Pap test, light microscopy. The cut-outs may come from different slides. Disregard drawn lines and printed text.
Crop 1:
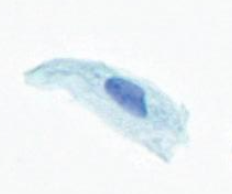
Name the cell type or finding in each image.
This shows squamous metaplasia.
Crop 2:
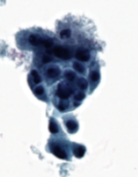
The finding here is endocervical glandular cell(s).
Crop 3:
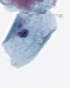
The finding here is intermediate squamous cell(s).
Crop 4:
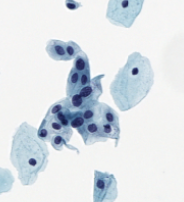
Read as atypical squamous cells of undetermined significance (ASC-US).